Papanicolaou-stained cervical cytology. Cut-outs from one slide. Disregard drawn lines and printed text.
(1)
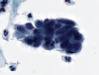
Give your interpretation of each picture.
The finding here is endocervical adenocarcinoma.
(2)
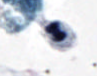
Polymorphonuclear neutrophil(s).
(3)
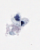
The finding here is polymorphonuclear neutrophil(s).
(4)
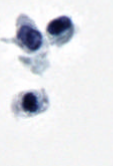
Polymorphonuclear neutrophil(s).
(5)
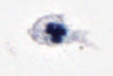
Read as polymorphonuclear neutrophil(s).
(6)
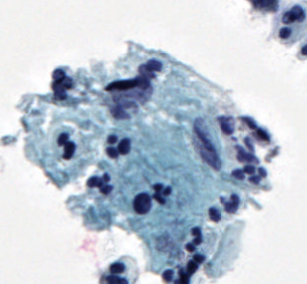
Intermediate squamous cell(s).
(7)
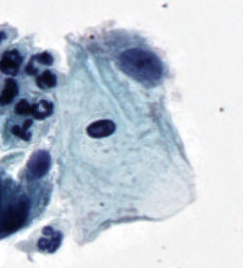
Interpretation: intermediate squamous cell(s).
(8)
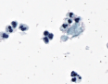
Read as polymorphonuclear neutrophil(s).